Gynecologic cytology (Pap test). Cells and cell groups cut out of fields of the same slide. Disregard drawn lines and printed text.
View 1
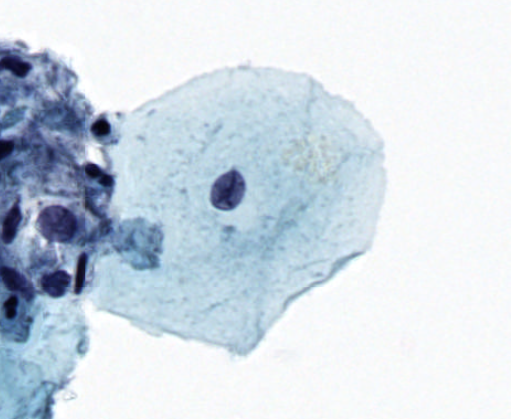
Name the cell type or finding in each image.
Intermediate squamous cell(s).
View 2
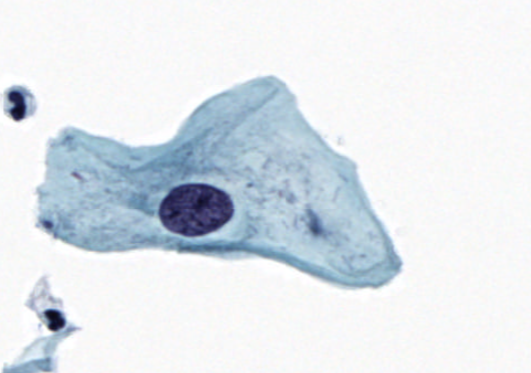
Atypical squamous cells of undetermined significance (ASC-US). Category: epithelial cell abnormality, squamous.
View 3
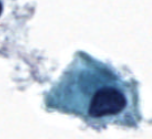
This shows squamous metaplasia.
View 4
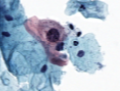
Interpretation: atypical squamous cells of undetermined significance (ASC-US).